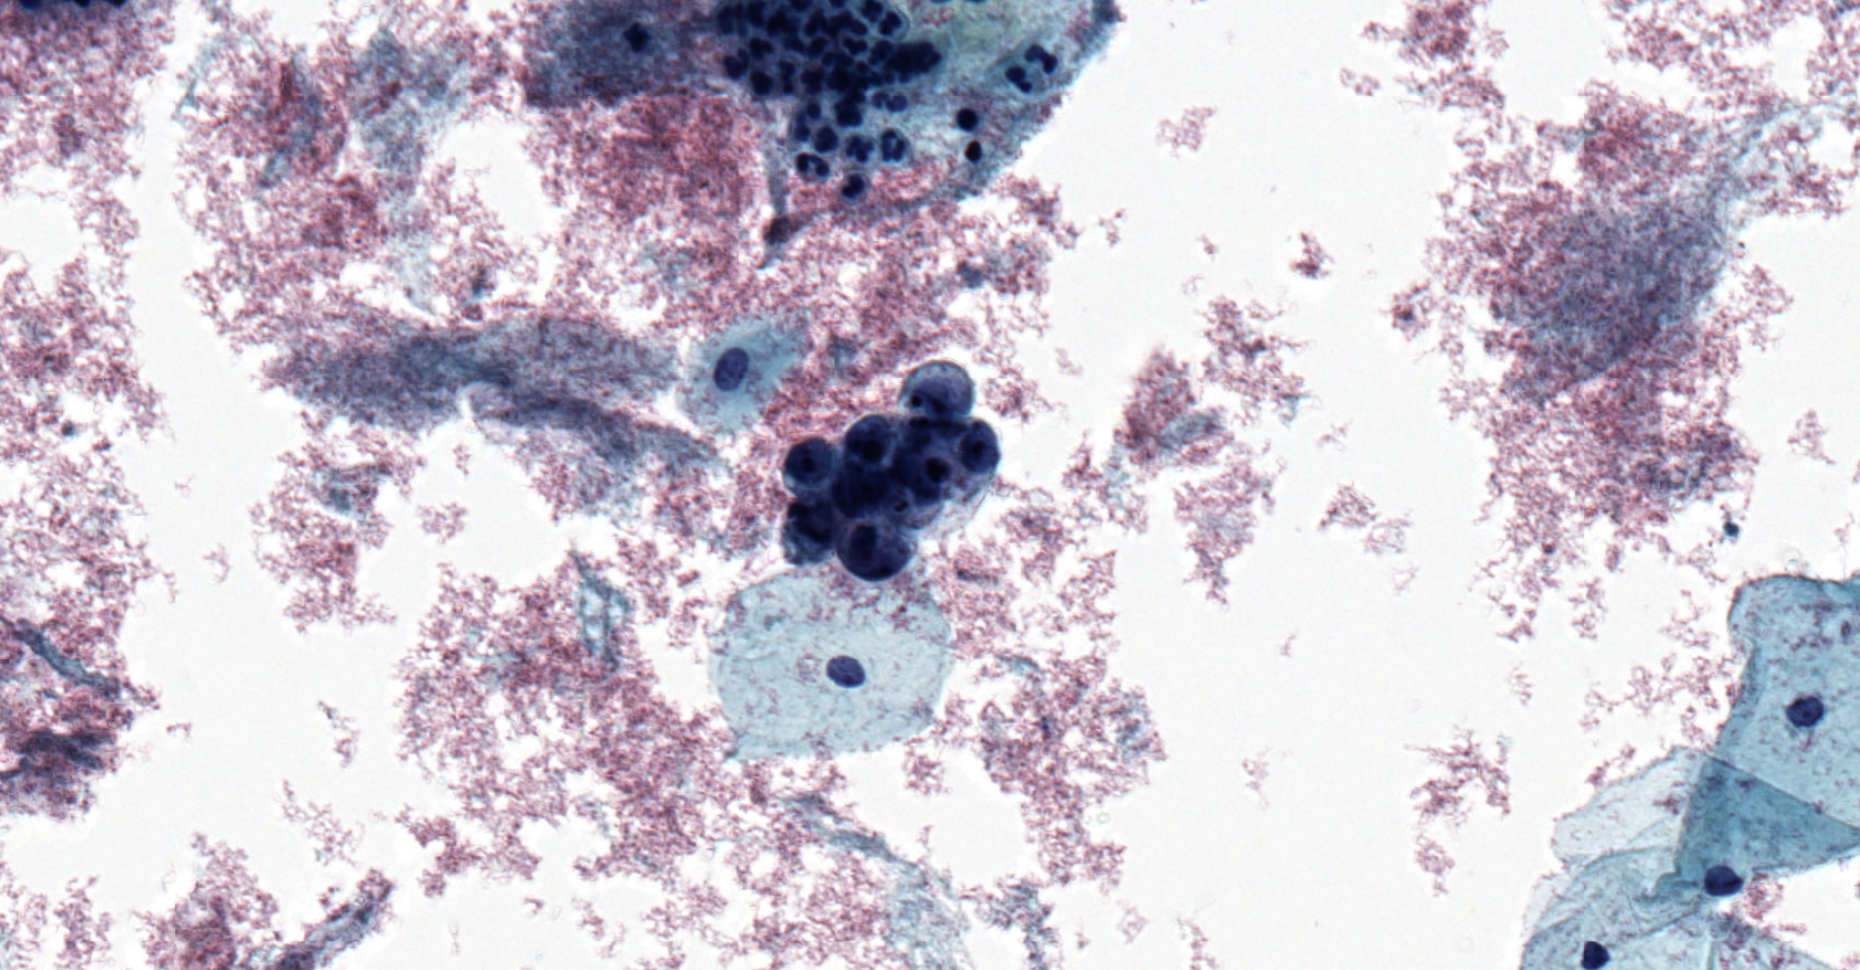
Cervical Pap test under the microscope.
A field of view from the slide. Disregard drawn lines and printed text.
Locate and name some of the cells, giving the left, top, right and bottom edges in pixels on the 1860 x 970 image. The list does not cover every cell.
- left=699, top=589, right=1027, bottom=768: intermediate squamous cell(s)
- left=1486, top=519, right=1860, bottom=960: intermediate squamous cell(s)